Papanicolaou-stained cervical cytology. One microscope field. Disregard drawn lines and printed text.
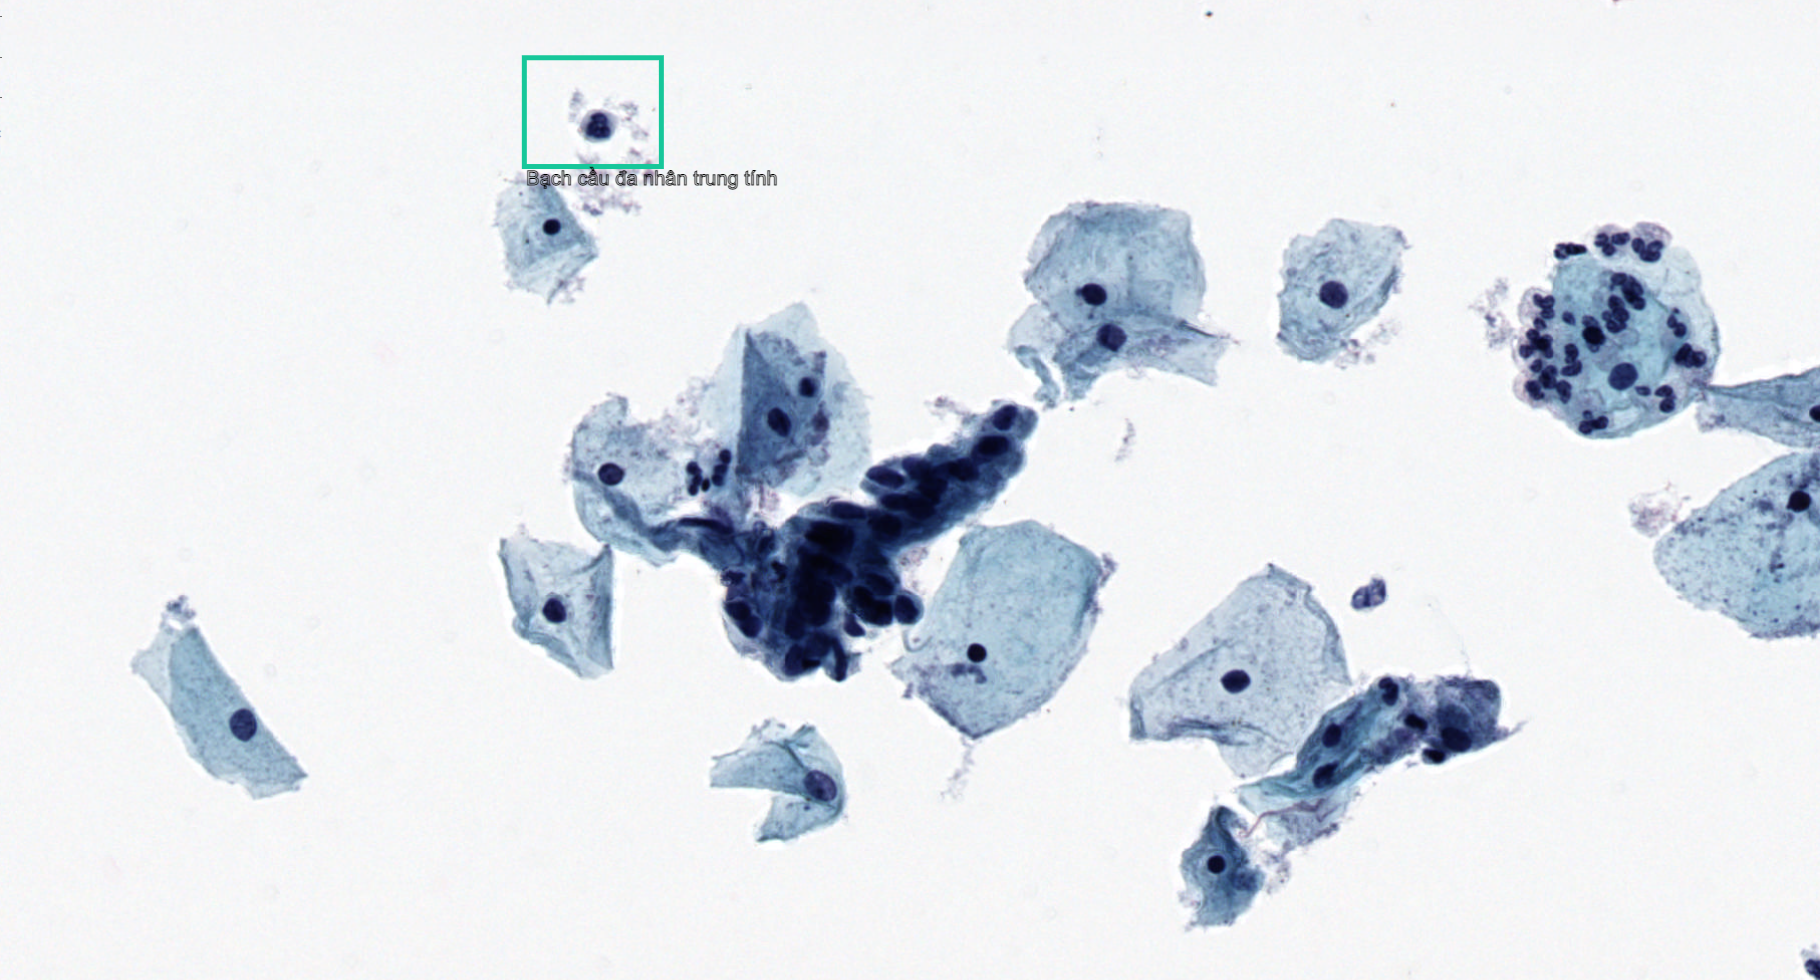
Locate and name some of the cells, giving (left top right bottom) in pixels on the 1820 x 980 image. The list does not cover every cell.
1. Intermediate squamous cell(s): (55 593 399 881)
2. Intermediate squamous cell(s): (64 560 338 859)
3. Intermediate squamous cell(s): (413 490 638 707)
4. Superficial squamous cell(s): (458 155 648 303)
5. Polymorphonuclear neutrophil(s): (524 58 661 167)
6. Endocervical glandular cell(s): (689 456 1014 642)
7. Intermediate squamous cell(s): (698 698 895 863)
8. Superficial squamous cell(s): (870 508 1133 743)
9. Intermediate squamous cell(s): (1116 543 1357 825)
10. Intermediate squamous cell(s): (1226 173 1465 399)
11. Intermediate squamous cell(s): (1266 204 1467 378)